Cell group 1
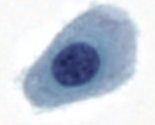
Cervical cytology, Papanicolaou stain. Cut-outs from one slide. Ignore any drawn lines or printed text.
The finding here is parabasal cell(s).
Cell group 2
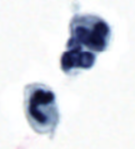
The finding here is polymorphonuclear neutrophil(s).
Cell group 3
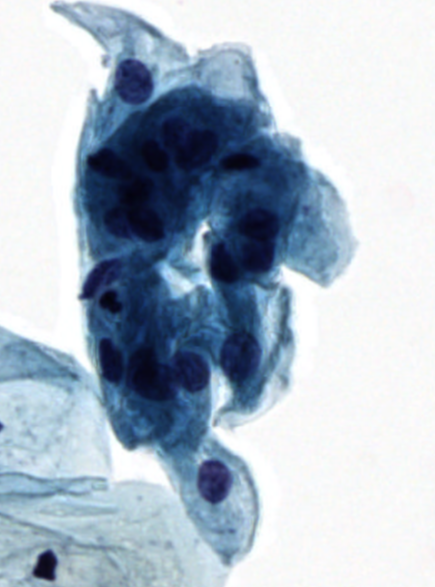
Intermediate squamous cell(s). Category: normal cellular component.
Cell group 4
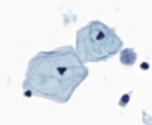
This shows intermediate squamous cell(s).
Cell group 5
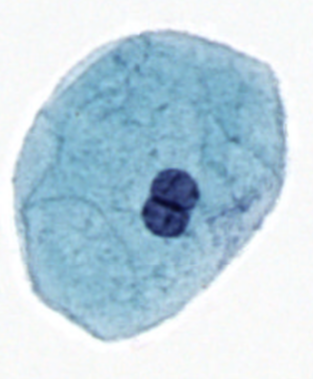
Squamous cell(s) with repair. Category: non-neoplastic finding.